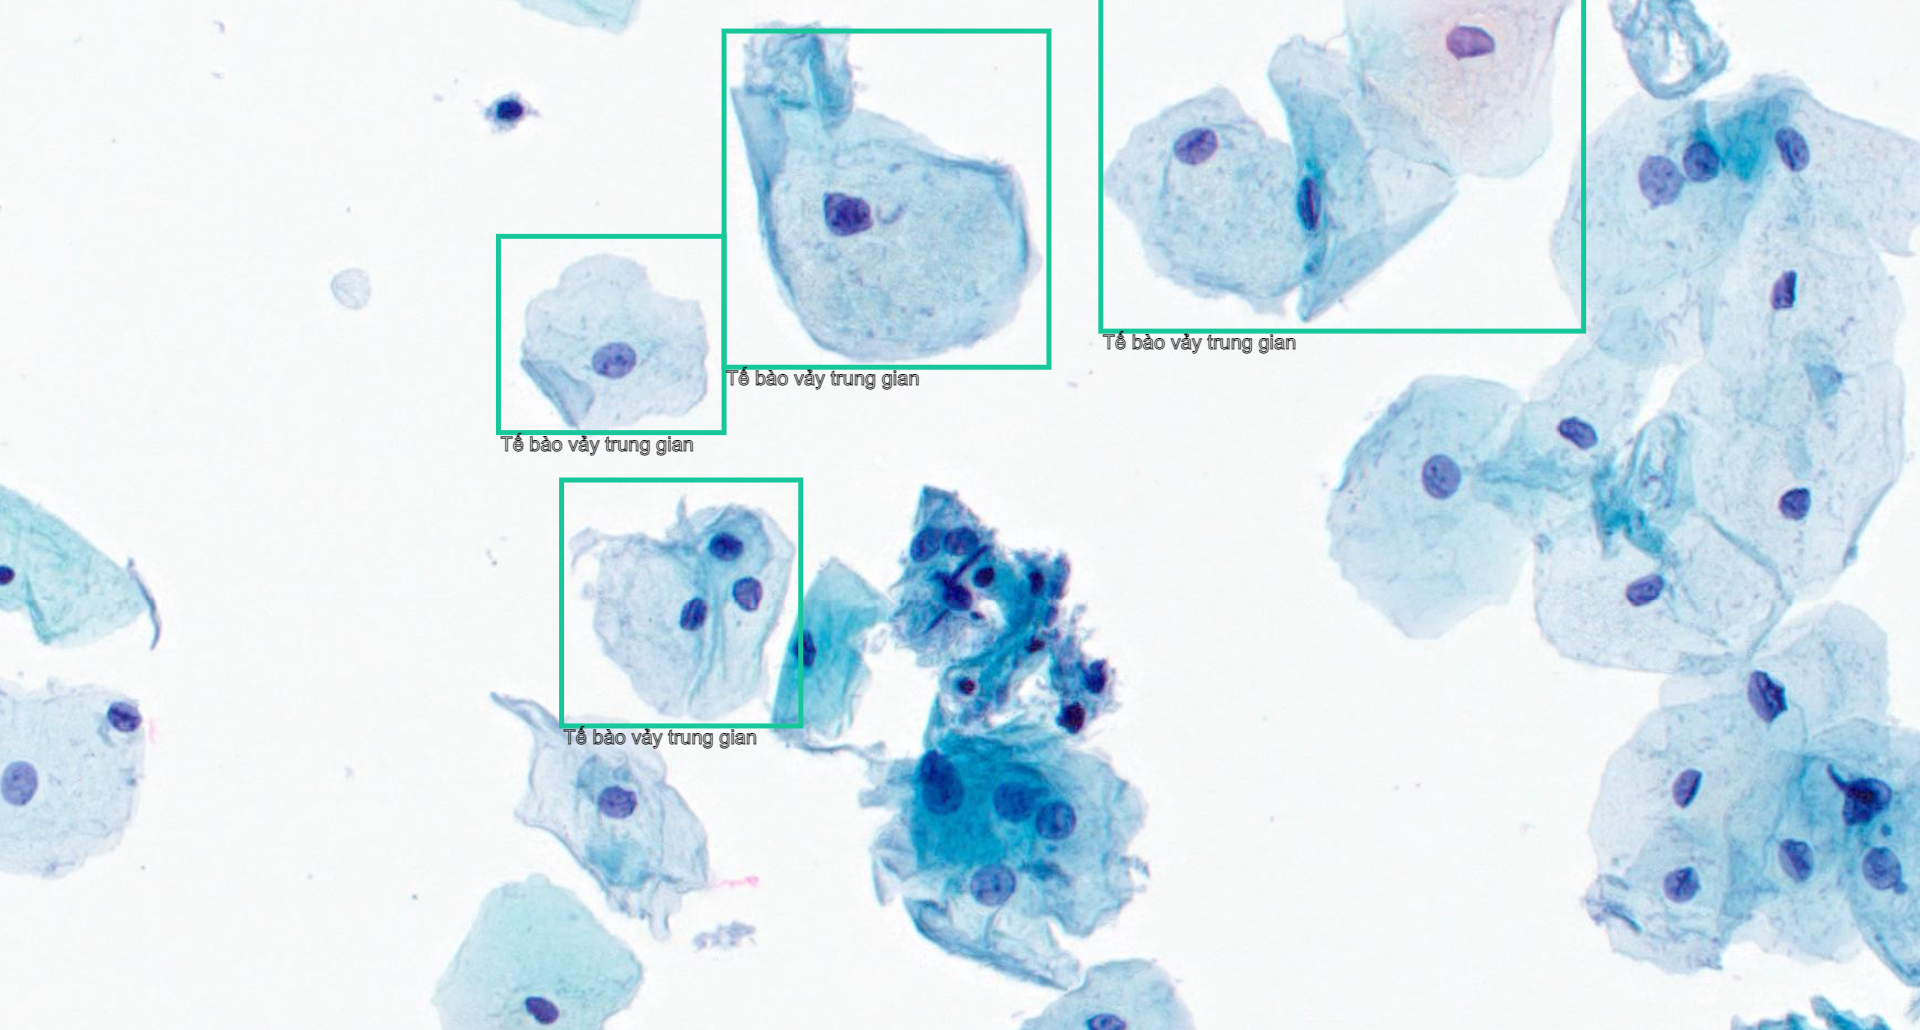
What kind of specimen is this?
Gynecologic cytology (Pap test).
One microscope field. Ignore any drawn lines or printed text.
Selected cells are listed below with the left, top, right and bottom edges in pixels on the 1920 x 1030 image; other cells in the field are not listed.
- left=476, top=681, right=738, bottom=929: intermediate squamous cell(s)
- left=498, top=236, right=724, bottom=433: intermediate squamous cell(s)
- left=562, top=480, right=801, bottom=726: intermediate squamous cell(s)
- left=724, top=31, right=1049, bottom=367: intermediate squamous cell(s)
- left=855, top=692, right=1162, bottom=967: intermediate squamous cell(s)
- left=1101, top=0, right=1584, bottom=331: intermediate squamous cell(s)
- left=1317, top=78, right=1918, bottom=670: intermediate squamous cell(s)
- left=1548, top=588, right=1920, bottom=981: intermediate squamous cell(s)